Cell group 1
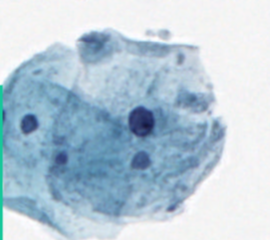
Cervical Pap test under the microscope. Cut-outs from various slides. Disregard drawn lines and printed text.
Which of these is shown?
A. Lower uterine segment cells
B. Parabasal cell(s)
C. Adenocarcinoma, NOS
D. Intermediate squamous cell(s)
D. Intermediate squamous cell(s)
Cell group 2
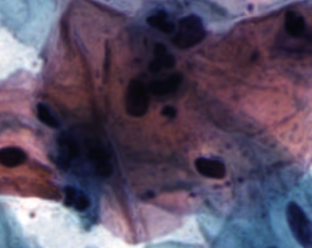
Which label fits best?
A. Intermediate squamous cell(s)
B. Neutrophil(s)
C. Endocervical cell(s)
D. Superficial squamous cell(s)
D. Superficial squamous cell(s)